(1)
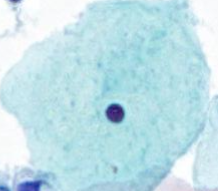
Pap test, light microscopy.
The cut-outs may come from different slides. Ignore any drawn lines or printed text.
Finding: superficial squamous cell(s)
Category: normal cellular component
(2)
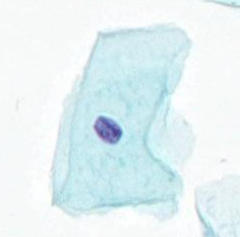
Finding: intermediate squamous cell(s)
Category: normal cellular component
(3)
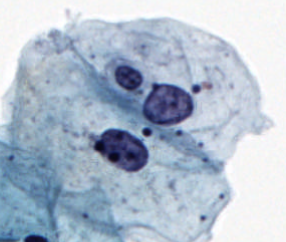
Finding: low-grade squamous intraepithelial lesion (LSIL)
Category: epithelial cell abnormality, squamous
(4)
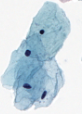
Finding: superficial squamous cell(s)
Category: normal cellular component
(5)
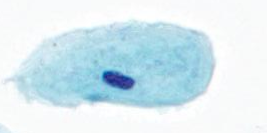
Finding: superficial squamous cell(s)
Category: normal cellular component